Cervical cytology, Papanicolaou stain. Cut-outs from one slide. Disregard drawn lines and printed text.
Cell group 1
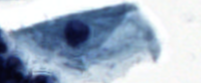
Seen here: superficial squamous cell(s) (category: normal cellular component).
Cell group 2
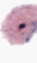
Superficial squamous cell(s). Category: normal cellular component.
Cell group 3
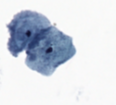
Interpretation: superficial squamous cell(s).
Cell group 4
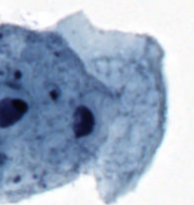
Intermediate squamous cell(s).